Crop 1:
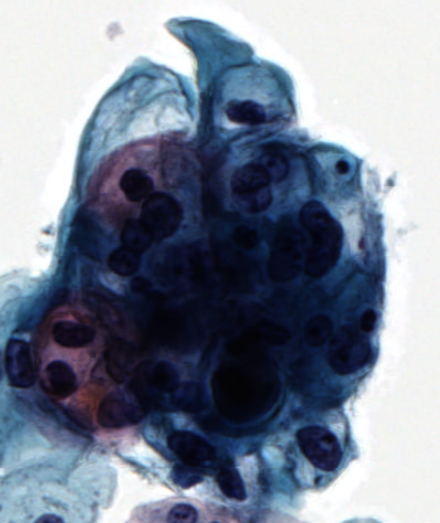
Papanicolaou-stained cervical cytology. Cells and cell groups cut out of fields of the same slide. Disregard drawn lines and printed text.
Finding: atypical squamous cells of undetermined significance (ASC-US)
Category: epithelial cell abnormality, squamous
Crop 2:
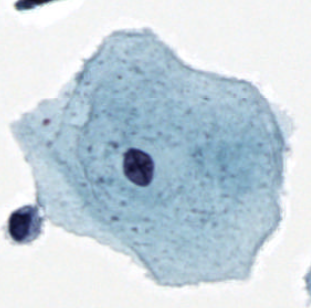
Finding: intermediate squamous cell(s)
Category: normal cellular component
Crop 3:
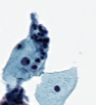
Finding: intermediate squamous cell(s)
Category: normal cellular component
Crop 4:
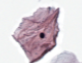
Finding: superficial squamous cell(s)
Category: normal cellular component
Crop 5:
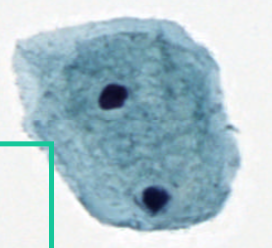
Finding: intermediate squamous cell(s)
Category: normal cellular component
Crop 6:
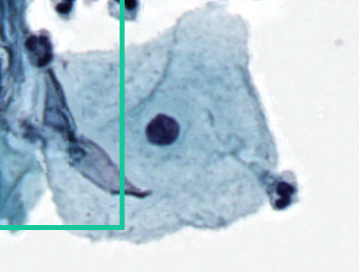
Finding: intermediate squamous cell(s)
Category: normal cellular component
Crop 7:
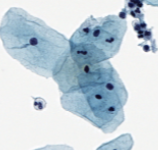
Finding: intermediate squamous cell(s)
Category: normal cellular component
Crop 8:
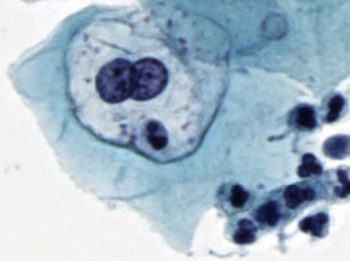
Finding: LSIL
Category: epithelial cell abnormality, squamous